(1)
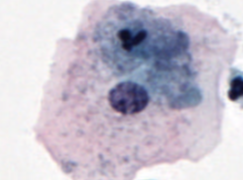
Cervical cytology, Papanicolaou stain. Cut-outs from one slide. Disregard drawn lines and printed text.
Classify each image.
Atypical squamous cells of undetermined significance (ASC-US).
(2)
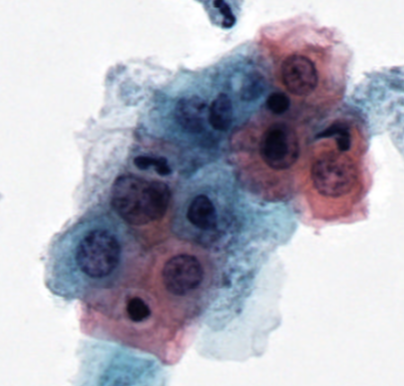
Atypical squamous cells of undetermined significance (ASC-US). Category: epithelial cell abnormality, squamous.
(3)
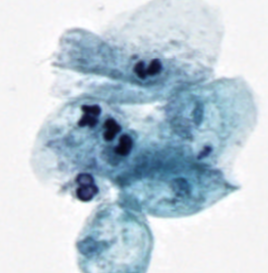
Seen here: superficial squamous cell(s) (category: normal cellular component).
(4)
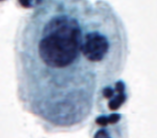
Seen here: intermediate squamous cell(s) (category: normal cellular component).
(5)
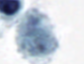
Interpretation: Trichomonas vaginalis.
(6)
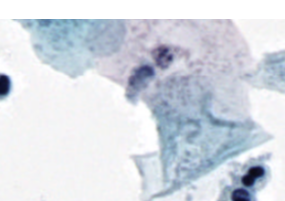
Seen here: superficial squamous cell(s) (category: normal cellular component).